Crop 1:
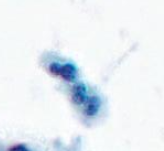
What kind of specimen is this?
Cervical Pap test under the microscope.
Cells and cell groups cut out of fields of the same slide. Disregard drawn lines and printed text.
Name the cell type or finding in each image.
The finding here is neutrophil(s).
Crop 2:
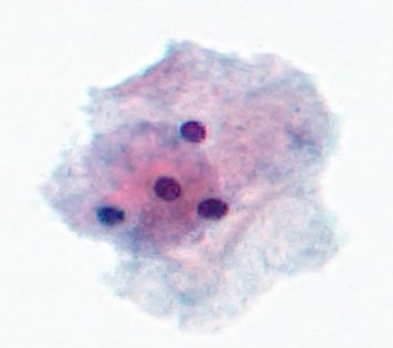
Interpretation: Gardnerella vaginalis.
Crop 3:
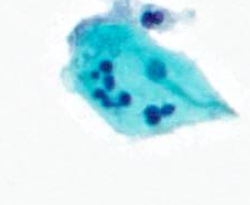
Seen here: superficial squamous cell(s) (category: normal cellular component).